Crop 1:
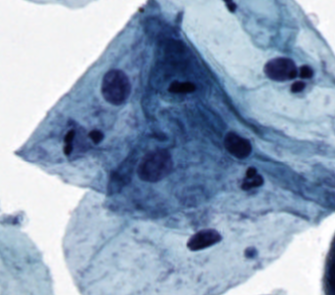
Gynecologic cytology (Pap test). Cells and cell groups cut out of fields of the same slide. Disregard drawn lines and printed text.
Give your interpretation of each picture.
The finding here is intermediate squamous cell(s).
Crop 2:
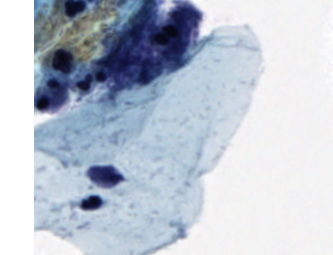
Read as intermediate squamous cell(s).